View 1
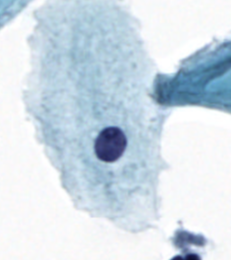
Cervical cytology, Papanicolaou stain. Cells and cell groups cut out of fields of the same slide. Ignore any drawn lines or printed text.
Interpretation: intermediate squamous cell(s).
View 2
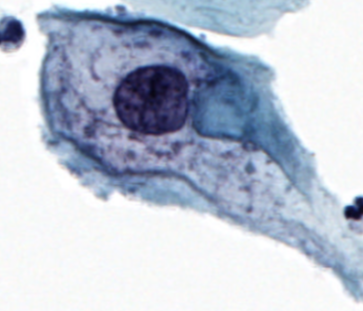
LSIL.
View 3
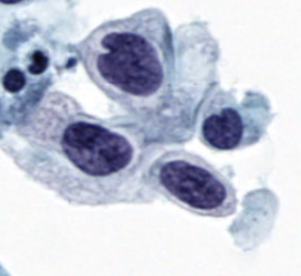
High-grade squamous intraepithelial lesion (HSIL).